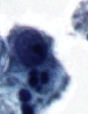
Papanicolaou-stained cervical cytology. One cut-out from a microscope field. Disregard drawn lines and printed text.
Finding: low-grade squamous intraepithelial lesion (LSIL)
Category: epithelial cell abnormality, squamous